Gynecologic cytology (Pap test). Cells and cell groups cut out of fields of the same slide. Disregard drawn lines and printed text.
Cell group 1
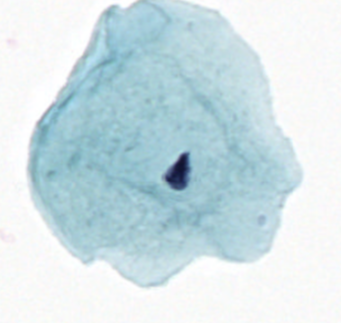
{"finding": "superficial squamous cell(s)", "category": "normal cellular component"}
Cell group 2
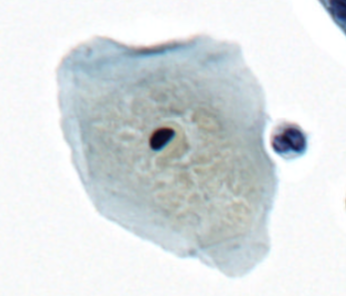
{"finding": "superficial squamous cell(s)", "category": "normal cellular component"}
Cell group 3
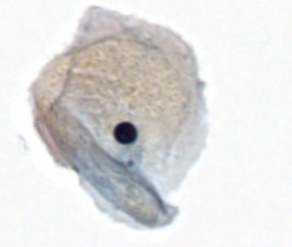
{"finding": "superficial squamous cell(s)", "category": "normal cellular component"}
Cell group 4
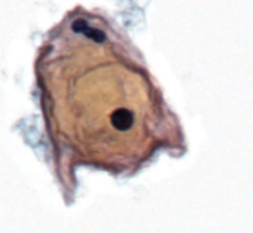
{"finding": "superficial squamous cell(s)", "category": "normal cellular component"}
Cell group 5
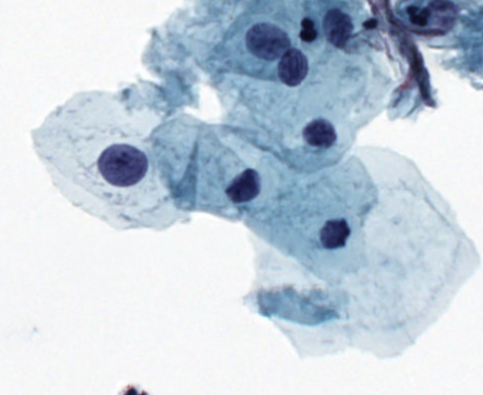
{"finding": "ASC-US", "category": "epithelial cell abnormality, squamous"}